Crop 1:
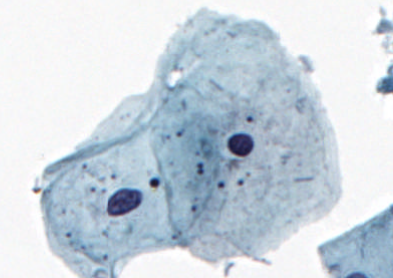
Papanicolaou-stained cervical cytology.
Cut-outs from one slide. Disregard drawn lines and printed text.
This shows superficial squamous cell(s).
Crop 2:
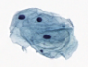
Superficial squamous cell(s). Category: normal cellular component.
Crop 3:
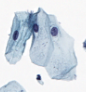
Superficial squamous cell(s).
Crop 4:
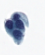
Seen here: endocervical cell(s) (category: normal cellular component).
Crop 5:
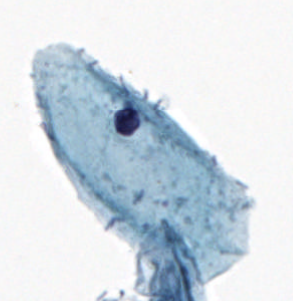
The finding here is superficial squamous cell(s).